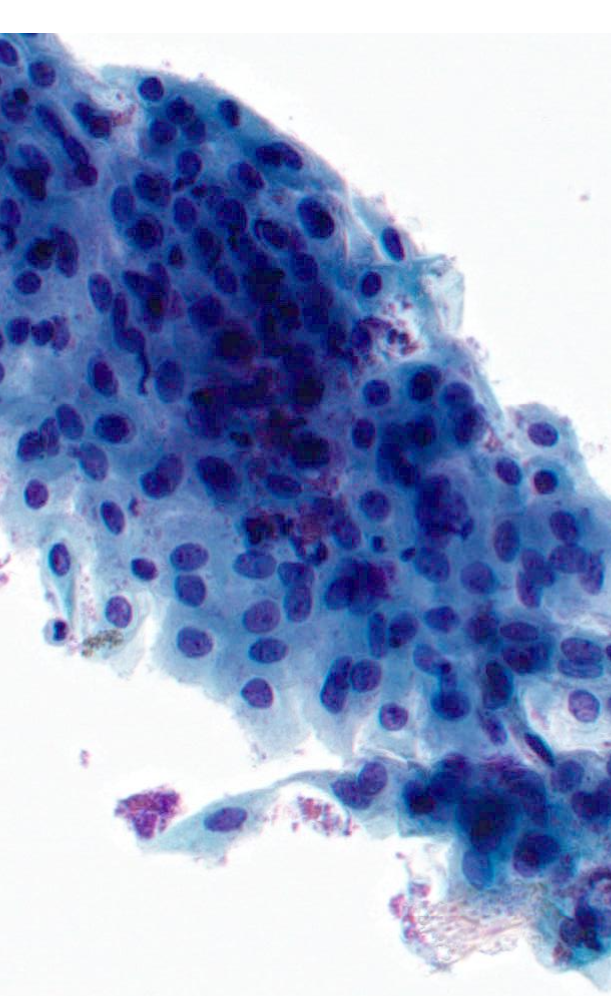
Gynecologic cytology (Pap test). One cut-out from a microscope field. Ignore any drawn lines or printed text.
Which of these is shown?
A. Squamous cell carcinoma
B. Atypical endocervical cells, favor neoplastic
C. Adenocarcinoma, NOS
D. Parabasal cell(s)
D. Parabasal cell(s)